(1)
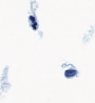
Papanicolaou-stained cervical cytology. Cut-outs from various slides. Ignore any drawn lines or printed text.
{"finding": "neutrophil(s)"}
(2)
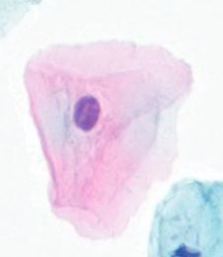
{"finding": "superficial squamous cell(s)", "category": "normal cellular component"}